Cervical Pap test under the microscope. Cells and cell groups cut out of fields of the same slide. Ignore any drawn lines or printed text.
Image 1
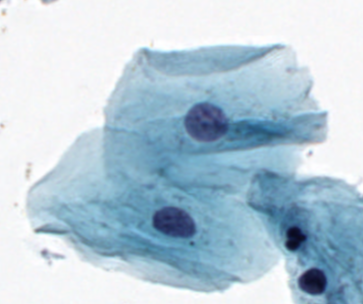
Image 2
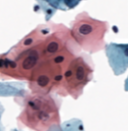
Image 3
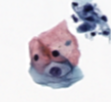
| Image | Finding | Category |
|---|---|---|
| 1 | intermediate squamous cell(s) | normal cellular component |
| 2 | low-grade squamous intraepithelial lesion (LSIL) | epithelial cell abnormality, squamous |
| 3 | low-grade squamous intraepithelial lesion (LSIL) | epithelial cell abnormality, squamous |